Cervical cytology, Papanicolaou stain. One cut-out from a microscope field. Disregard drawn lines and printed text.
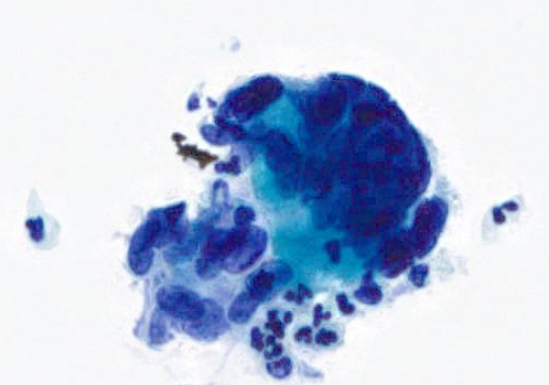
Interpretation: adenocarcinoma in situ.